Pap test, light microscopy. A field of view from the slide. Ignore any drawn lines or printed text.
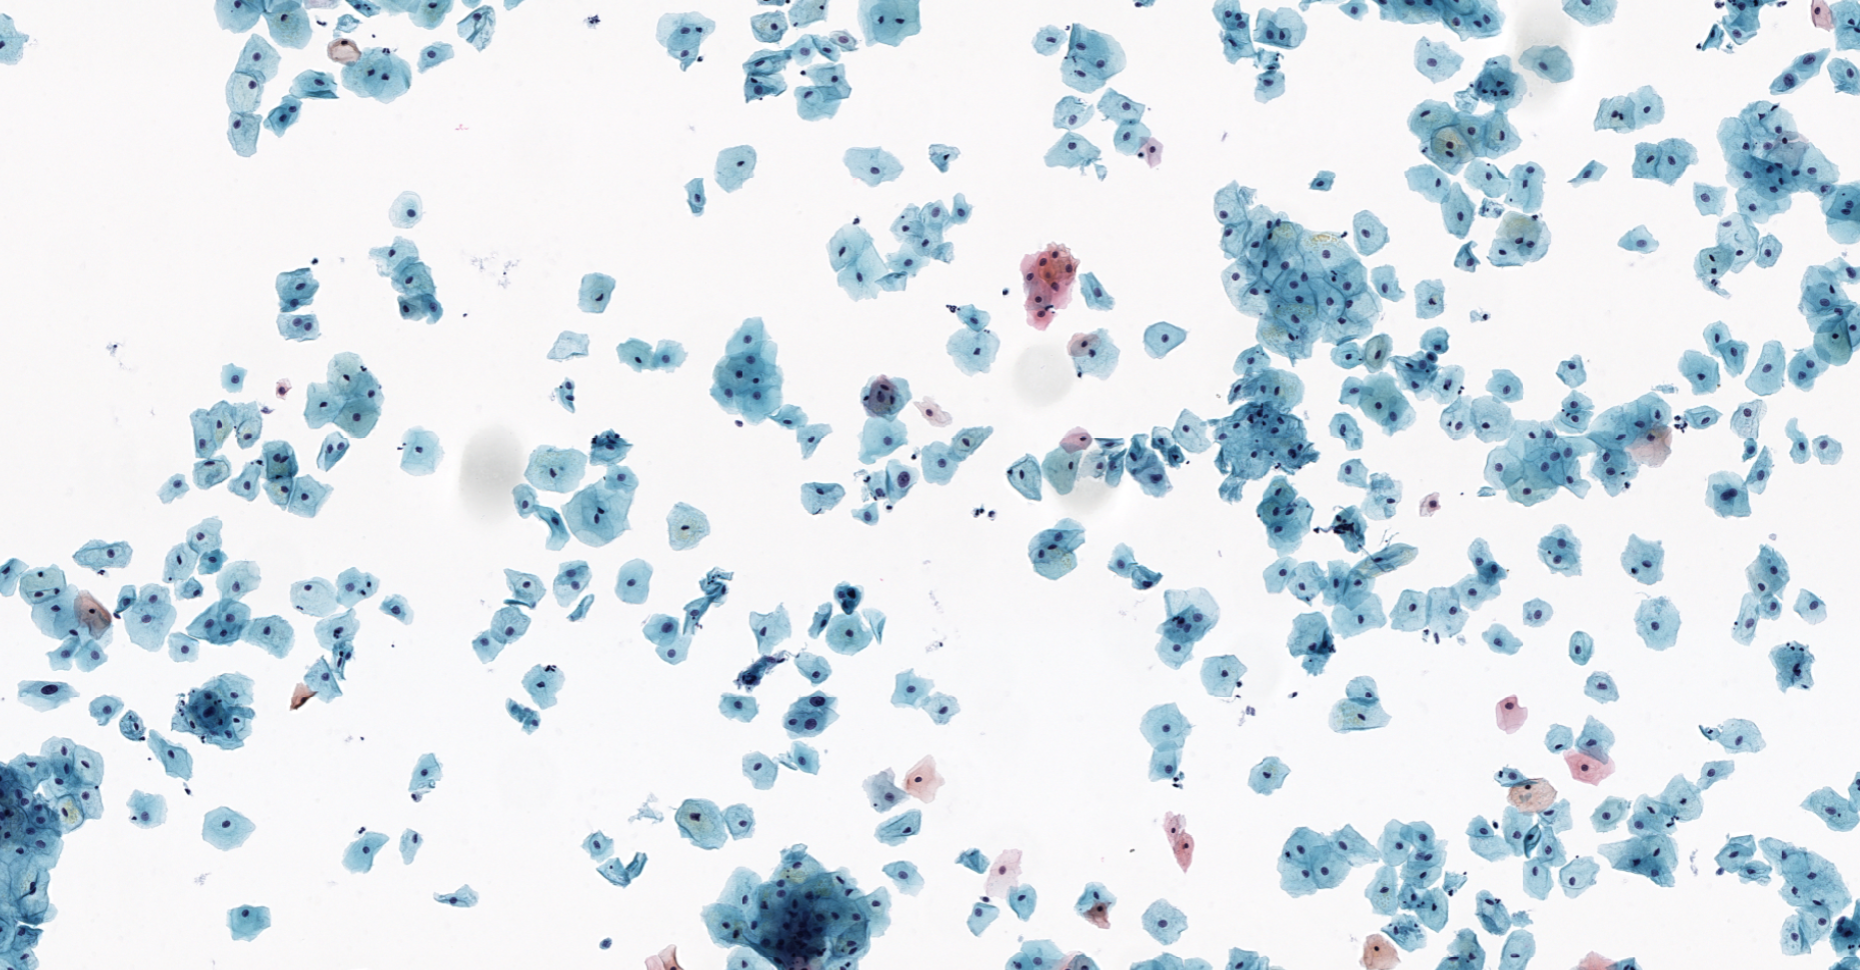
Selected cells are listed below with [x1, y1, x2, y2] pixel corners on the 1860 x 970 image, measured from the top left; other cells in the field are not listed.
Low-grade squamous intraepithelial lesion (LSIL) at [861, 438, 953, 525]